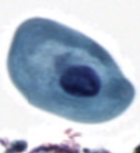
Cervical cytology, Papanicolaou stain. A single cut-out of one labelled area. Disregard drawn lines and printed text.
{"finding": "squamous metaplasia", "category": "non-neoplastic finding"}